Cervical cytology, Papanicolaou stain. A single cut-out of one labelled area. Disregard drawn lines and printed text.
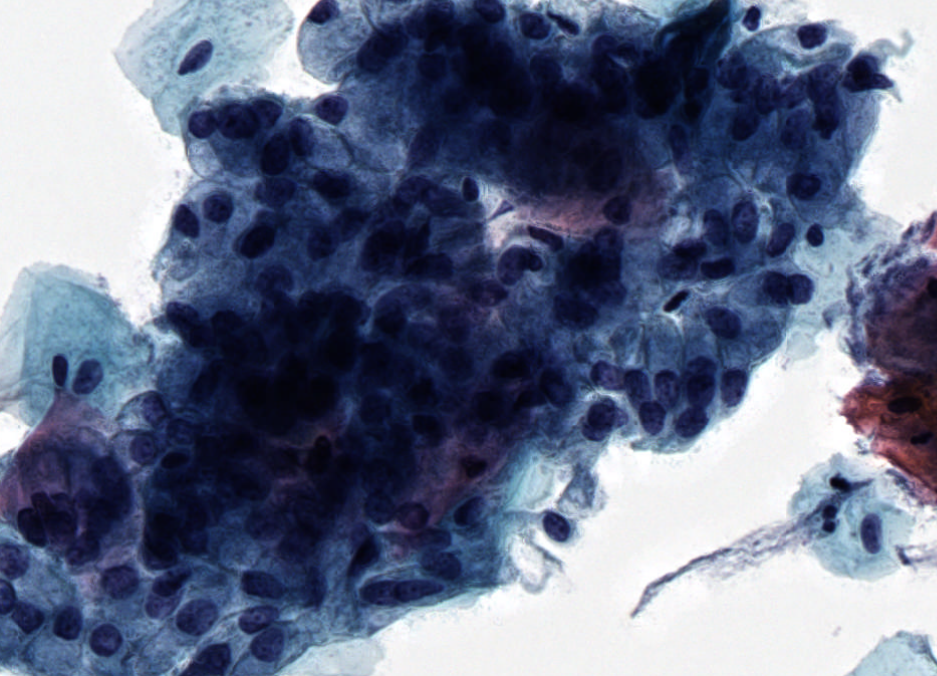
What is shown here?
Seen here: endocervical cell(s) (category: normal cellular component).